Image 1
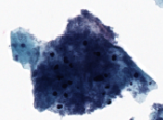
Papanicolaou-stained cervical cytology.
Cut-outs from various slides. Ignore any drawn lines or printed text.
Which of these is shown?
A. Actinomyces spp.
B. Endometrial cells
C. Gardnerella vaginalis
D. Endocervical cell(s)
C. Gardnerella vaginalis
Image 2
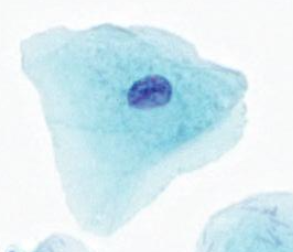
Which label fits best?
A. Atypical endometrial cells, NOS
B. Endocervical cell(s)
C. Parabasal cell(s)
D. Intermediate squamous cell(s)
D. Intermediate squamous cell(s)
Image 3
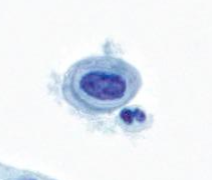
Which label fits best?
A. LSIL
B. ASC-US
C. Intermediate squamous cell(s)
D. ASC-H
D. ASC-H